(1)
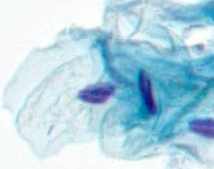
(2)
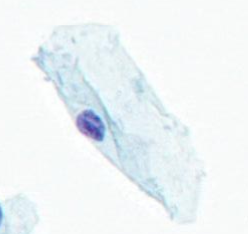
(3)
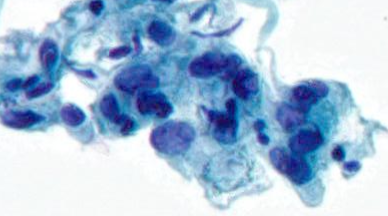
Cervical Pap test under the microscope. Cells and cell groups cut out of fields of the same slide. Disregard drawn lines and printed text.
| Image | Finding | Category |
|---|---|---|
| 1 | superficial squamous cell(s) | normal cellular component |
| 2 | intermediate squamous cell(s) | normal cellular component |
| 3 | atypical glandular cells, favor neoplastic | epithelial cell abnormality, glandular |